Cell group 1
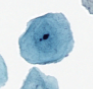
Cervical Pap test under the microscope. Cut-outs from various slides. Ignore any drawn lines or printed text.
Finding: superficial squamous cell(s)
Category: normal cellular component
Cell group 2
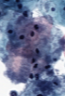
Finding: shift in flora suggestive of bacterial vaginosis
Category: organism
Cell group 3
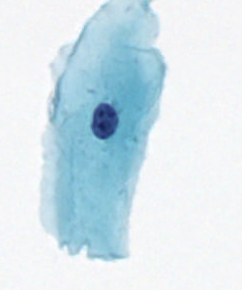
Finding: intermediate squamous cell(s)
Category: normal cellular component
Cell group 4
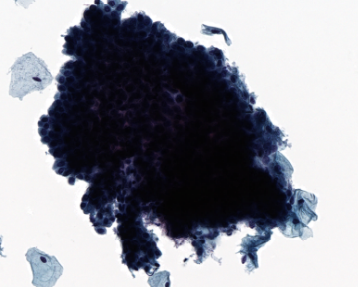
Finding: LSIL
Category: epithelial cell abnormality, squamous
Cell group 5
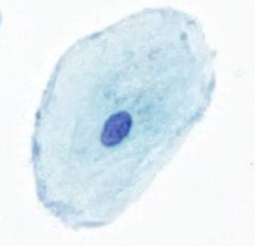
Finding: intermediate squamous cell(s)
Category: normal cellular component